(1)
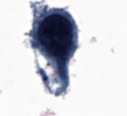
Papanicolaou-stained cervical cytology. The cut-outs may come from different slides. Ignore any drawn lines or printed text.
{"finding": "HSV-infected cell(s)", "category": "organism"}
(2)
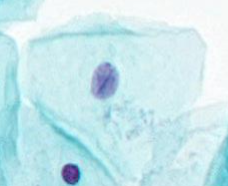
{"finding": "intermediate squamous cell(s)", "category": "normal cellular component"}